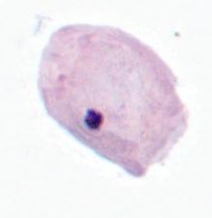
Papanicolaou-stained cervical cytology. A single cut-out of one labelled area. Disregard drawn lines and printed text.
Finding: superficial squamous cell(s)
Category: normal cellular component